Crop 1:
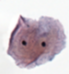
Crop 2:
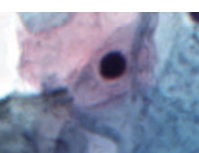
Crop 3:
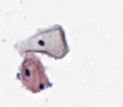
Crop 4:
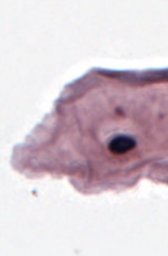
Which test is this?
Pap test, light microscopy.
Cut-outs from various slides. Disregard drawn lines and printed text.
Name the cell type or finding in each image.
Crop 1: superficial squamous cell(s)
Crop 2: superficial squamous cell(s)
Crop 3: superficial squamous cell(s)
Crop 4: superficial squamous cell(s)